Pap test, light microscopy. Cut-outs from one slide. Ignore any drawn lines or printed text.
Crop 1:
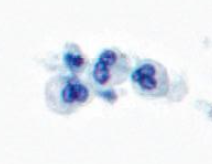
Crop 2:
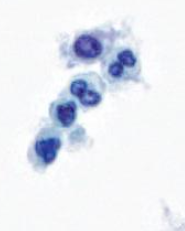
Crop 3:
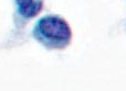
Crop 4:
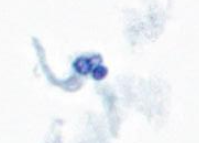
Crop 1: neutrophil(s)
Crop 2: neutrophil(s)
Crop 3: histiocyte(s)
Crop 4: neutrophil(s)